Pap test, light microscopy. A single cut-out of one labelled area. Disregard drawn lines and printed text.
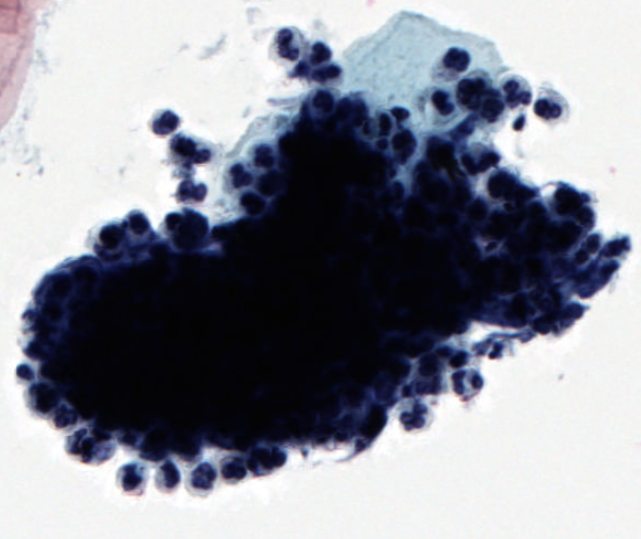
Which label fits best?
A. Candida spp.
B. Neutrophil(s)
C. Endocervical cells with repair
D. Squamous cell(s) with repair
B. Neutrophil(s)